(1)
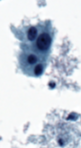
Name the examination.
Cervical cytology, Papanicolaou stain.
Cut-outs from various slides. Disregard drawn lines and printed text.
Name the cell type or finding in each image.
Atypical endocervical cells, NOS.
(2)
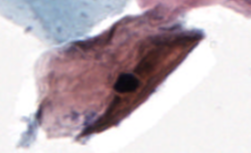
Interpretation: superficial squamous cell(s).
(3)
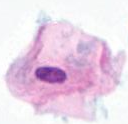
Seen here: ASC-US (category: epithelial cell abnormality, squamous).
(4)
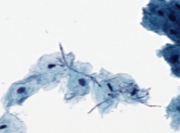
The finding here is Candida spp.
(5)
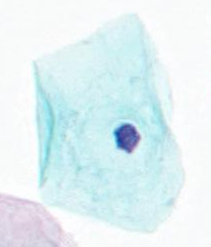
Superficial squamous cell(s). Category: normal cellular component.
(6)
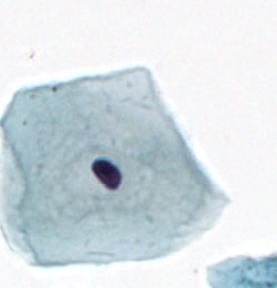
This shows intermediate squamous cell(s).
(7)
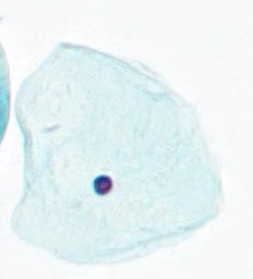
Read as superficial squamous cell(s).
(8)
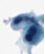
The finding here is squamous metaplasia.